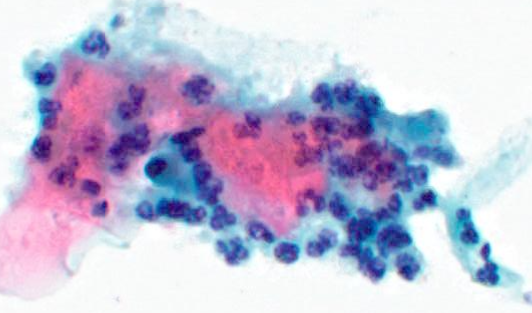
Cervical Pap test under the microscope.
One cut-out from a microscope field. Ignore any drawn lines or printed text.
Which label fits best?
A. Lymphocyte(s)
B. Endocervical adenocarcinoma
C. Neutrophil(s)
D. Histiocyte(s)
C. Neutrophil(s)